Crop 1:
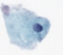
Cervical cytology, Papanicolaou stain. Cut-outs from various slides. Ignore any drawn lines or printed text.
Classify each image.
Intermediate squamous cell(s).
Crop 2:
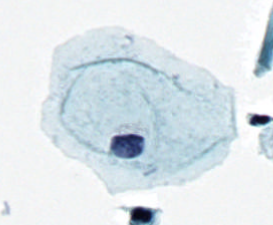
The finding here is intermediate squamous cell(s).
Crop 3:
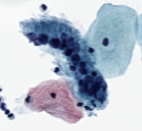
This shows endocervical glandular cell(s).
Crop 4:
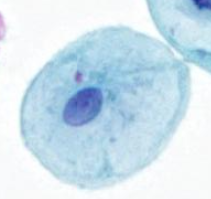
The finding here is intermediate squamous cell(s).
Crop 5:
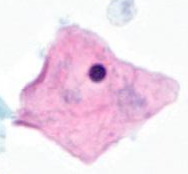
Seen here: superficial squamous cell(s) (category: normal cellular component).